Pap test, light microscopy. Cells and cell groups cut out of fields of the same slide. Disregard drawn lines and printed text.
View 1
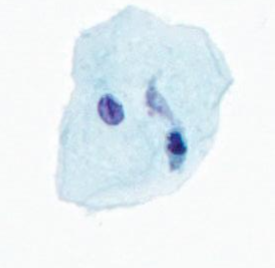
Intermediate squamous cell(s). Category: normal cellular component.
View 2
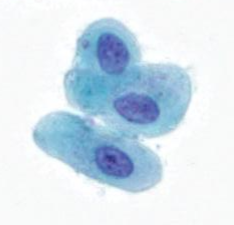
Interpretation: squamous metaplasia.
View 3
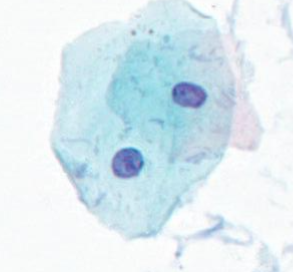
Interpretation: intermediate squamous cell(s).